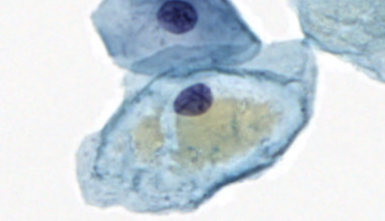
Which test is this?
Cervical cytology, Papanicolaou stain.
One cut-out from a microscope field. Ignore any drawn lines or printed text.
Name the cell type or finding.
Interpretation: intermediate squamous cell(s).